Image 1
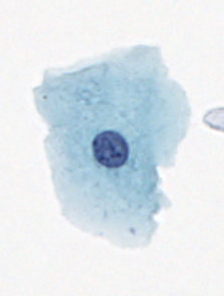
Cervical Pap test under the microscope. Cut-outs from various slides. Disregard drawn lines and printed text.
Finding: intermediate squamous cell(s)
Category: normal cellular component
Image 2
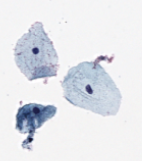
Finding: intermediate squamous cell(s)
Category: normal cellular component
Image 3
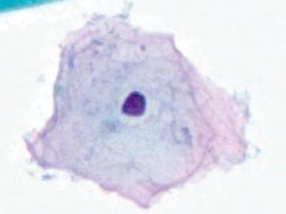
Finding: superficial squamous cell(s)
Category: normal cellular component
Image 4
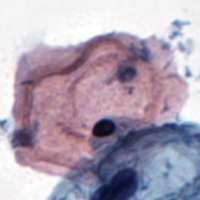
Finding: superficial squamous cell(s)
Category: normal cellular component
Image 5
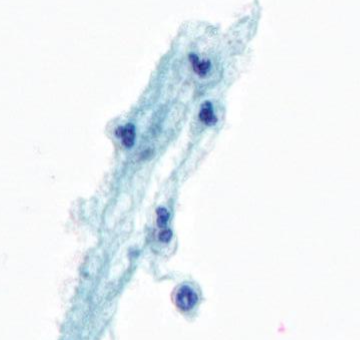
Finding: neutrophil(s)